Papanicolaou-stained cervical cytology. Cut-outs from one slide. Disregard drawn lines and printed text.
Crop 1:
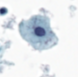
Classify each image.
Intermediate squamous cell(s).
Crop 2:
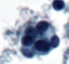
This shows atypical endocervical cells, NOS.
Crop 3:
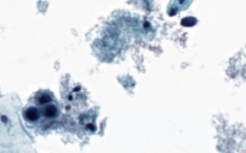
Seen here: atypical endocervical cells, NOS (category: epithelial cell abnormality, glandular).
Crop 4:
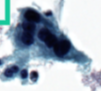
This shows atypical endocervical cells, NOS.
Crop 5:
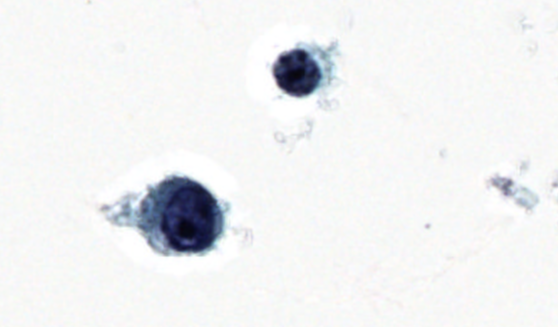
Read as endometrial cells.
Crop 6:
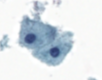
Interpretation: intermediate squamous cell(s).
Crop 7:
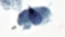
This shows endocervical glandular cell(s).
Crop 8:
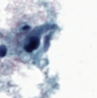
Atypical endocervical cells, NOS. Category: epithelial cell abnormality, glandular.